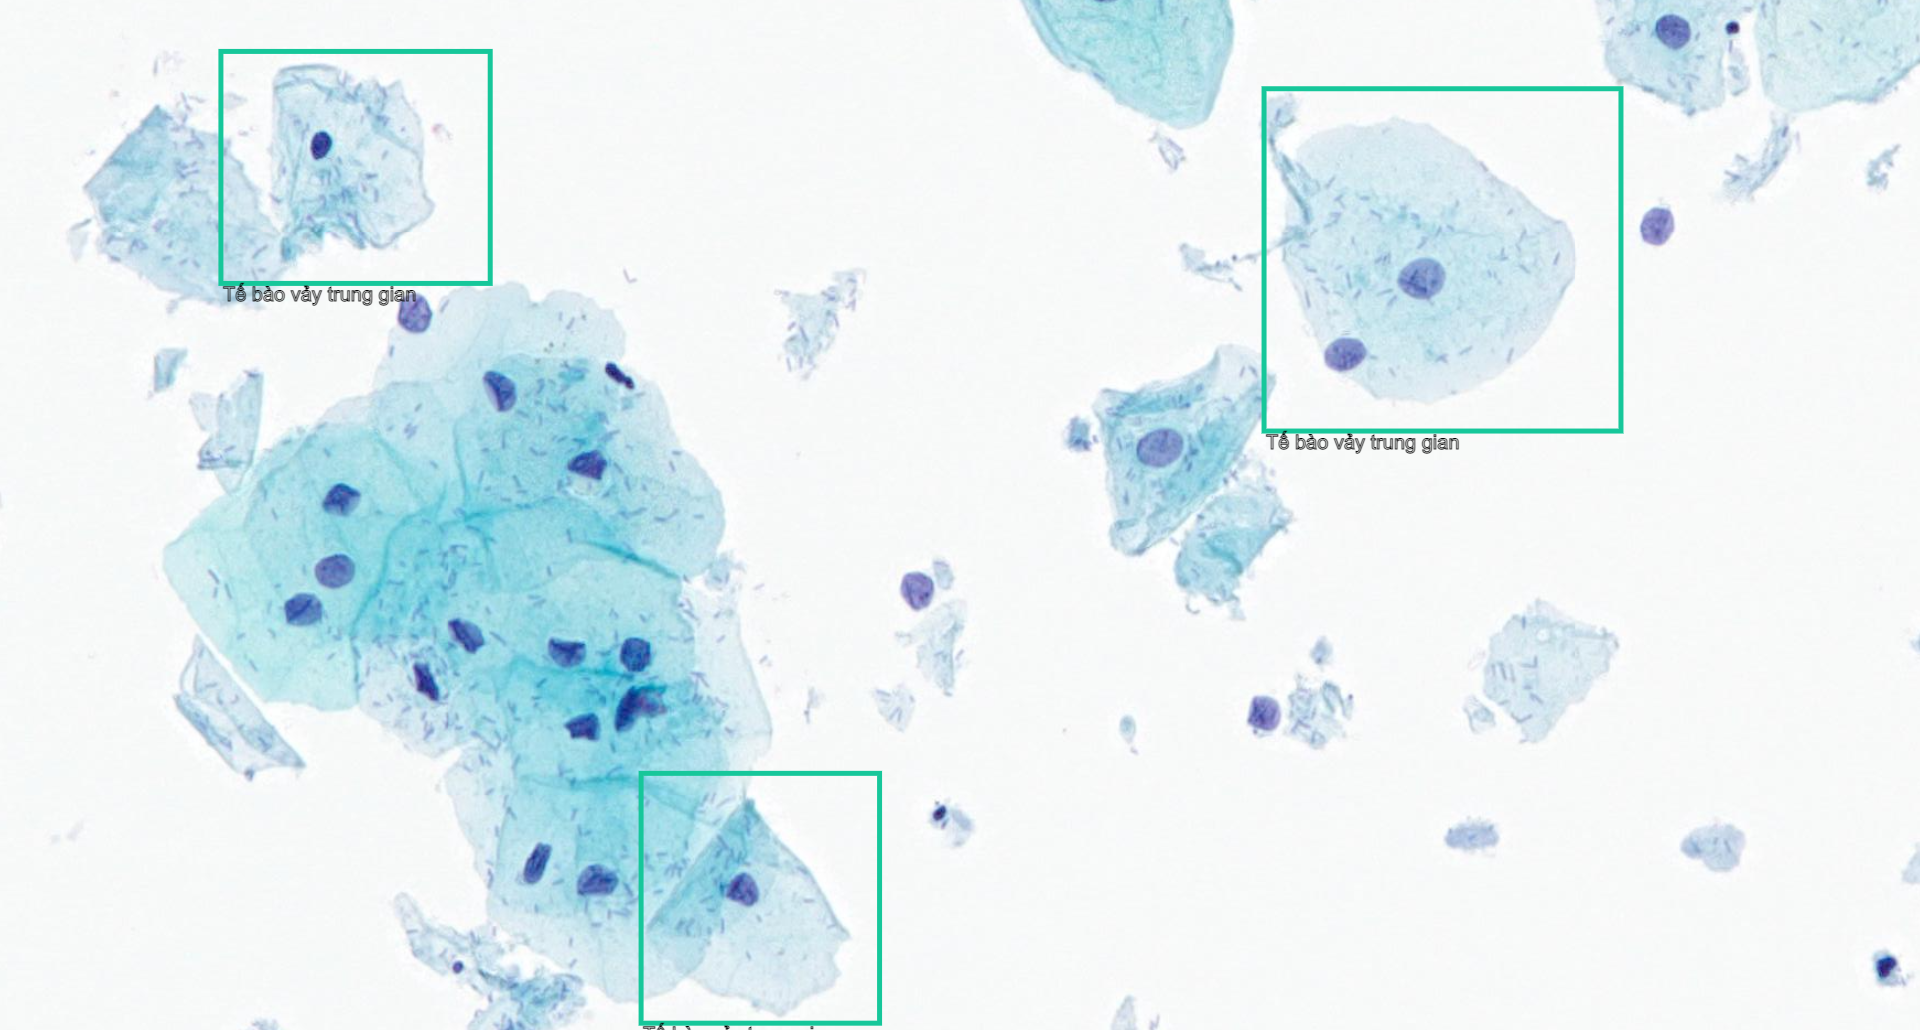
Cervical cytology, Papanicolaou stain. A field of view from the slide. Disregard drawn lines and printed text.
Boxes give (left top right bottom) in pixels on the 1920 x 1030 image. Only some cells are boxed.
1. Intermediate squamous cell(s): (221 51 490 283)
2. Intermediate squamous cell(s): (641 773 880 1023)
3. Lymphocyte(s): (855 528 974 644)
4. Intermediate squamous cell(s): (1047 332 1282 592)
5. Lymphocyte(s): (1223 683 1311 752)
6. Intermediate squamous cell(s): (1264 89 1621 431)
7. Lymphocyte(s): (1631 183 1722 292)